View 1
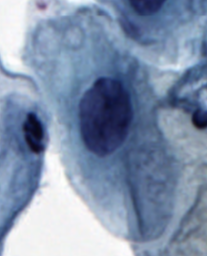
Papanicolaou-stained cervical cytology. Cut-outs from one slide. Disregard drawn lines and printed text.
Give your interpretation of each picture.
The finding here is squamous cell(s) with repair.
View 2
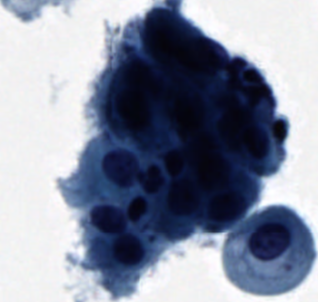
This shows endocervical cells with repair.
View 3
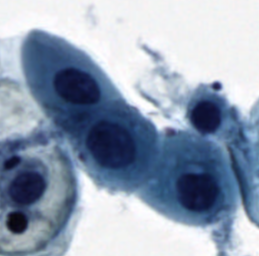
Parabasal cell(s). Category: normal cellular component.
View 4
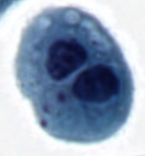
Interpretation: histiocyte(s).
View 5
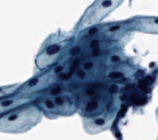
Seen here: intermediate squamous cell(s) (category: normal cellular component).